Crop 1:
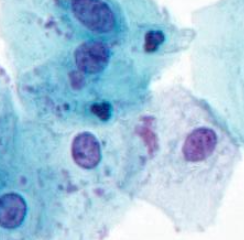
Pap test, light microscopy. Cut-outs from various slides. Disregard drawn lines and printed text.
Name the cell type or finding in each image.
Interpretation: Gardnerella vaginalis (shift in flora suggestive of bacterial vaginosis).
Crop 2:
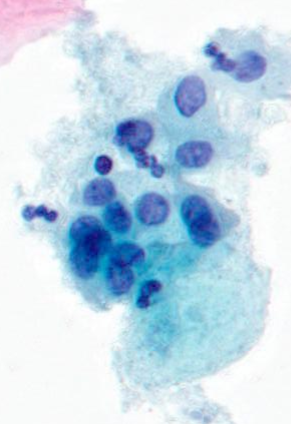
This shows parabasal cell(s).
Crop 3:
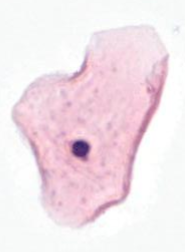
Seen here: superficial squamous cell(s) (category: normal cellular component).
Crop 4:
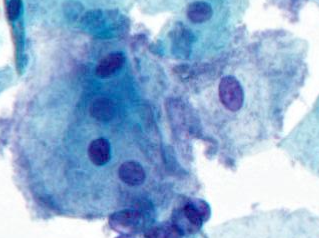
This shows Gardnerella vaginalis (shift in flora suggestive of bacterial vaginosis).
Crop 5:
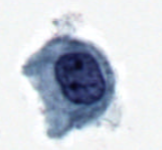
Basal cell(s).
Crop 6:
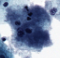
The finding here is Gardnerella vaginalis (shift in flora suggestive of bacterial vaginosis).